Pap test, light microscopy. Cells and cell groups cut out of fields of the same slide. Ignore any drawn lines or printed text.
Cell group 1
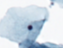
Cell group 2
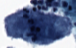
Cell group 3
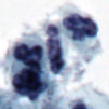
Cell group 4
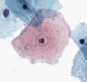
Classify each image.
Cell group 1: superficial squamous cell(s)
Cell group 2: Gardnerella vaginalis
Cell group 3: polymorphonuclear neutrophil(s)
Cell group 4: superficial squamous cell(s)